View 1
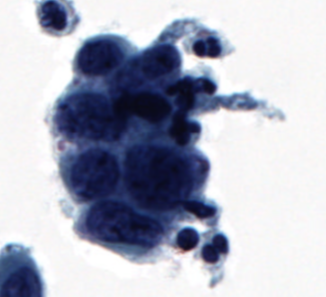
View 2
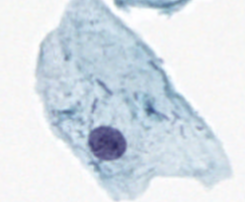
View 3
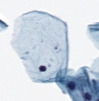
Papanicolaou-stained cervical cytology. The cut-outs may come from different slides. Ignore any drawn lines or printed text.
View 1: HSIL
View 2: intermediate squamous cell(s)
View 3: intermediate squamous cell(s)